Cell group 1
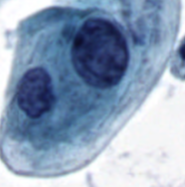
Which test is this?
Gynecologic cytology (Pap test).
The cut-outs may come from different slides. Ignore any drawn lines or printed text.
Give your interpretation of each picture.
Atypical squamous cells of undetermined significance (ASC-US).
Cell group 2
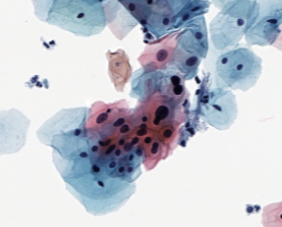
Interpretation: low-grade squamous intraepithelial lesion (LSIL).
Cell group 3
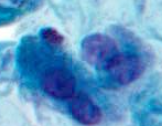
The finding here is atypical squamous cells of undetermined significance (ASC-US).
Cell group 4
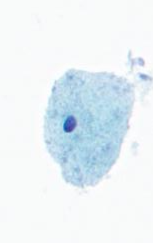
Intermediate squamous cell(s).
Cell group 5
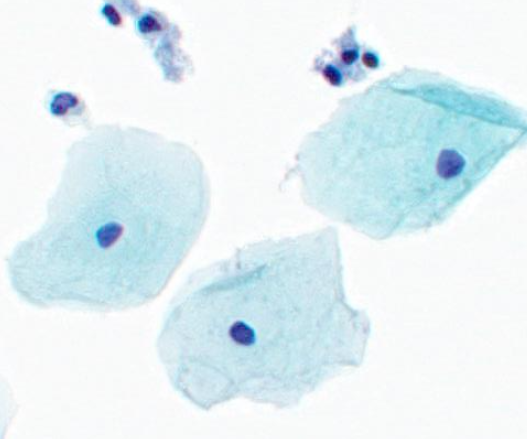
Interpretation: superficial squamous cell(s).
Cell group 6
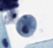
Squamous metaplasia. Category: non-neoplastic finding.
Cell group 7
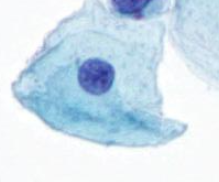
Interpretation: atypical squamous cells of undetermined significance (ASC-US).
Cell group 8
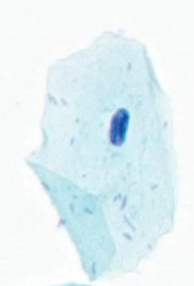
Interpretation: superficial squamous cell(s).